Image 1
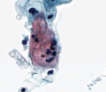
Gynecologic cytology (Pap test).
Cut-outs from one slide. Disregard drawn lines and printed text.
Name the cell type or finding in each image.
Interpretation: superficial squamous cell(s).
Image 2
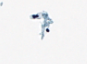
Interpretation: neutrophil(s).
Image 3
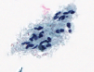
The finding here is neutrophil(s).